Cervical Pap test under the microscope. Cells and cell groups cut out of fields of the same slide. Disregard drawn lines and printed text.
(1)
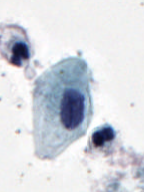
Finding: squamous metaplasia
Category: non-neoplastic finding
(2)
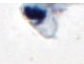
Finding: polymorphonuclear neutrophil(s)
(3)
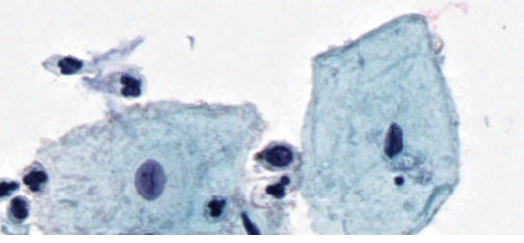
Finding: intermediate squamous cell(s)
Category: normal cellular component
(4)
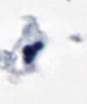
Finding: polymorphonuclear neutrophil(s)
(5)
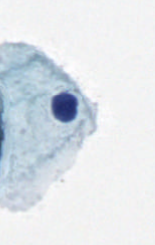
Finding: intermediate squamous cell(s)
Category: normal cellular component
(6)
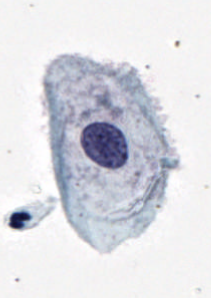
Finding: parabasal cell(s)
Category: normal cellular component
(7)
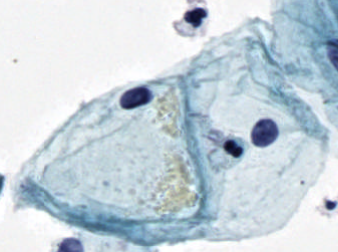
Finding: intermediate squamous cell(s)
Category: normal cellular component
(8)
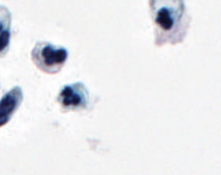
Finding: polymorphonuclear neutrophil(s)